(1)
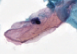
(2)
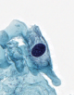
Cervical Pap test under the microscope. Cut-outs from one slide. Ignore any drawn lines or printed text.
Image 1: superficial squamous cell(s)
Image 2: LSIL